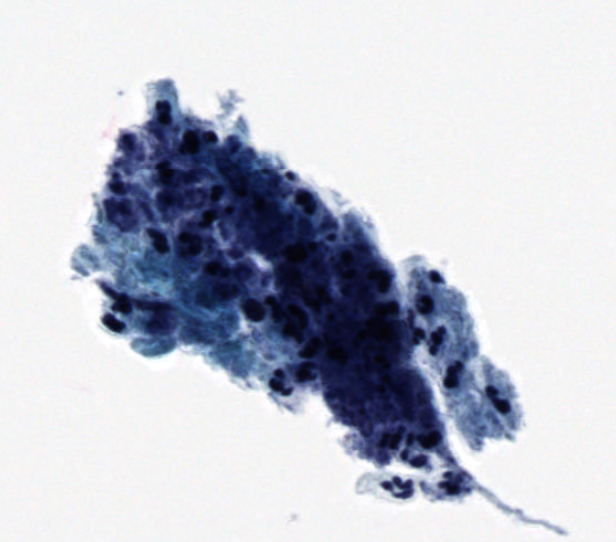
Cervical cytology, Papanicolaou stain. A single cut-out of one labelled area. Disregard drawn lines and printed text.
Read as polymorphonuclear neutrophil(s).